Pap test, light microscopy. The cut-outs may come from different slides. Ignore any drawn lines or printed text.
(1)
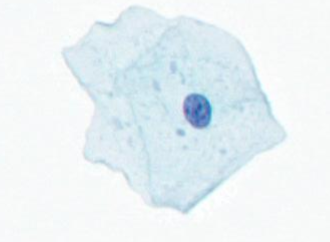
Intermediate squamous cell(s).
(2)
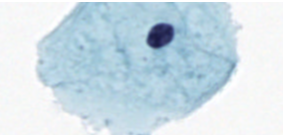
Read as superficial squamous cell(s).